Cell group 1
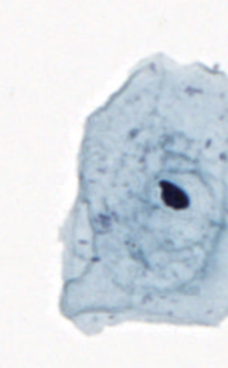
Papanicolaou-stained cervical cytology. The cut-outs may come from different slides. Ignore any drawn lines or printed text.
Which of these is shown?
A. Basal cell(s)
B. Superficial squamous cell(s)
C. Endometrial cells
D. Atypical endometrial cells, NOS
B. Superficial squamous cell(s)
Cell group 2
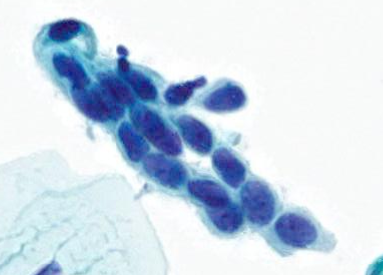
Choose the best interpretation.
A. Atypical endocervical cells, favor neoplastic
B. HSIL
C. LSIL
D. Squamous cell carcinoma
A. Atypical endocervical cells, favor neoplastic
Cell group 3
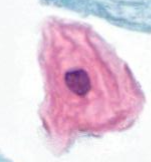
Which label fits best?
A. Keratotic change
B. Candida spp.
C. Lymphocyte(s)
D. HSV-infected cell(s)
A. Keratotic change